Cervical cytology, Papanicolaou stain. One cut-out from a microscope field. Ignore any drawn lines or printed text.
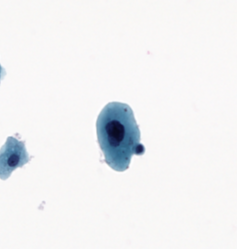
This shows atypical squamous cells of undetermined significance (ASC-US).